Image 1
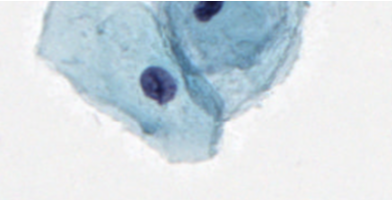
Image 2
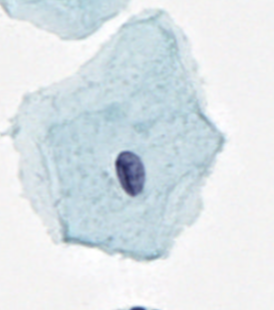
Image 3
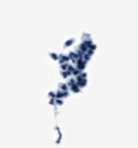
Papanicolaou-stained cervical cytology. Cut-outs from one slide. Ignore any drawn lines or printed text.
{"image_1": "intermediate squamous cell(s)", "image_2": "intermediate squamous cell(s)", "image_3": "endocervical cell(s)"}